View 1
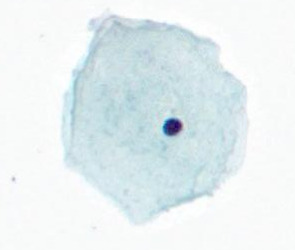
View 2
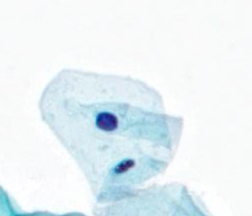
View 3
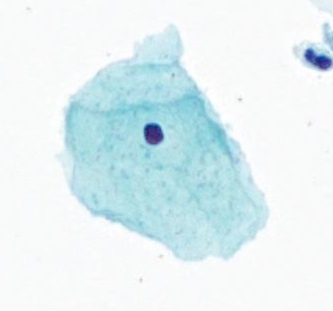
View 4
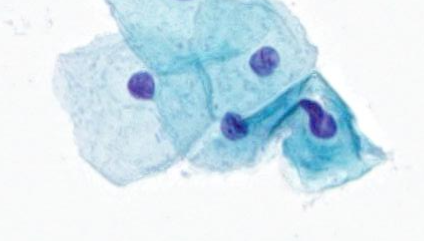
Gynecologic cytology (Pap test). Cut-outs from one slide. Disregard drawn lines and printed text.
{"view_1": "superficial squamous cell(s)", "view_2": "superficial squamous cell(s)", "view_3": "superficial squamous cell(s)", "view_4": "intermediate squamous cell(s)"}